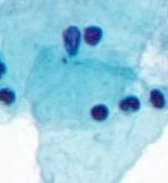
Cervical Pap test under the microscope.
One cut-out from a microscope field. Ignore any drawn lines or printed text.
{"finding": "superficial squamous cell(s)", "category": "normal cellular component"}